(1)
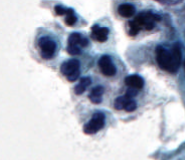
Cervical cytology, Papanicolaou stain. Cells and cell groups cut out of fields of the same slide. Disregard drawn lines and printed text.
Polymorphonuclear neutrophil(s).
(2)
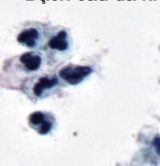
Read as polymorphonuclear neutrophil(s).
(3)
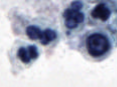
The finding here is polymorphonuclear neutrophil(s).
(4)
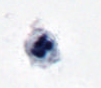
This shows polymorphonuclear neutrophil(s).
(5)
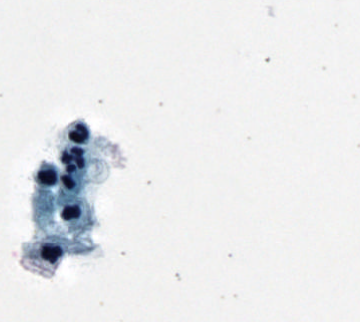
Read as polymorphonuclear neutrophil(s).
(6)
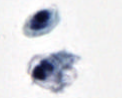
This shows polymorphonuclear neutrophil(s).
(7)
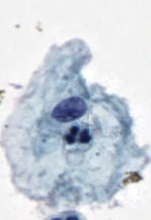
Intermediate squamous cell(s).
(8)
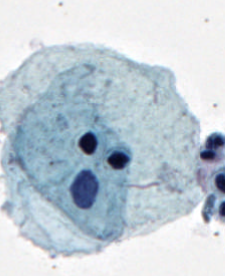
Intermediate squamous cell(s). Category: normal cellular component.